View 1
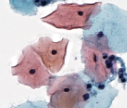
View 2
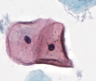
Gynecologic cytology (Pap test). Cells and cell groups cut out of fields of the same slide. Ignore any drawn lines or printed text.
View 1: superficial squamous cell(s)
View 2: superficial squamous cell(s)